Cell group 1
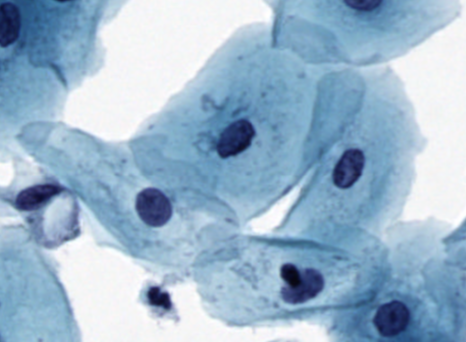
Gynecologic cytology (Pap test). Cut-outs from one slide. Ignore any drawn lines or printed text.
Intermediate squamous cell(s).
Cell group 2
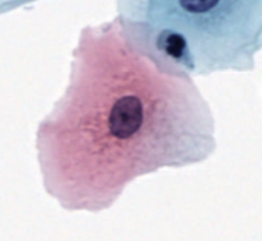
Seen here: intermediate squamous cell(s) (category: normal cellular component).
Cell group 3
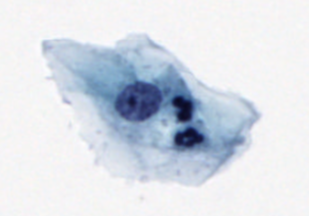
Read as intermediate squamous cell(s).
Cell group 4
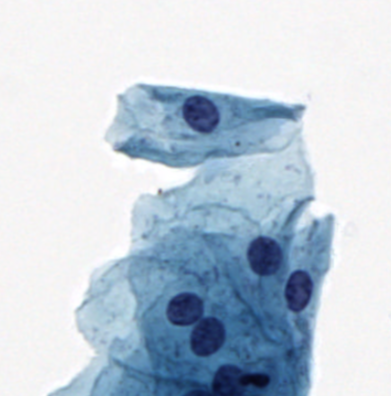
The finding here is intermediate squamous cell(s).
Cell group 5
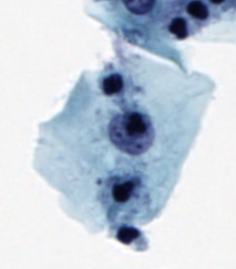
Read as intermediate squamous cell(s).